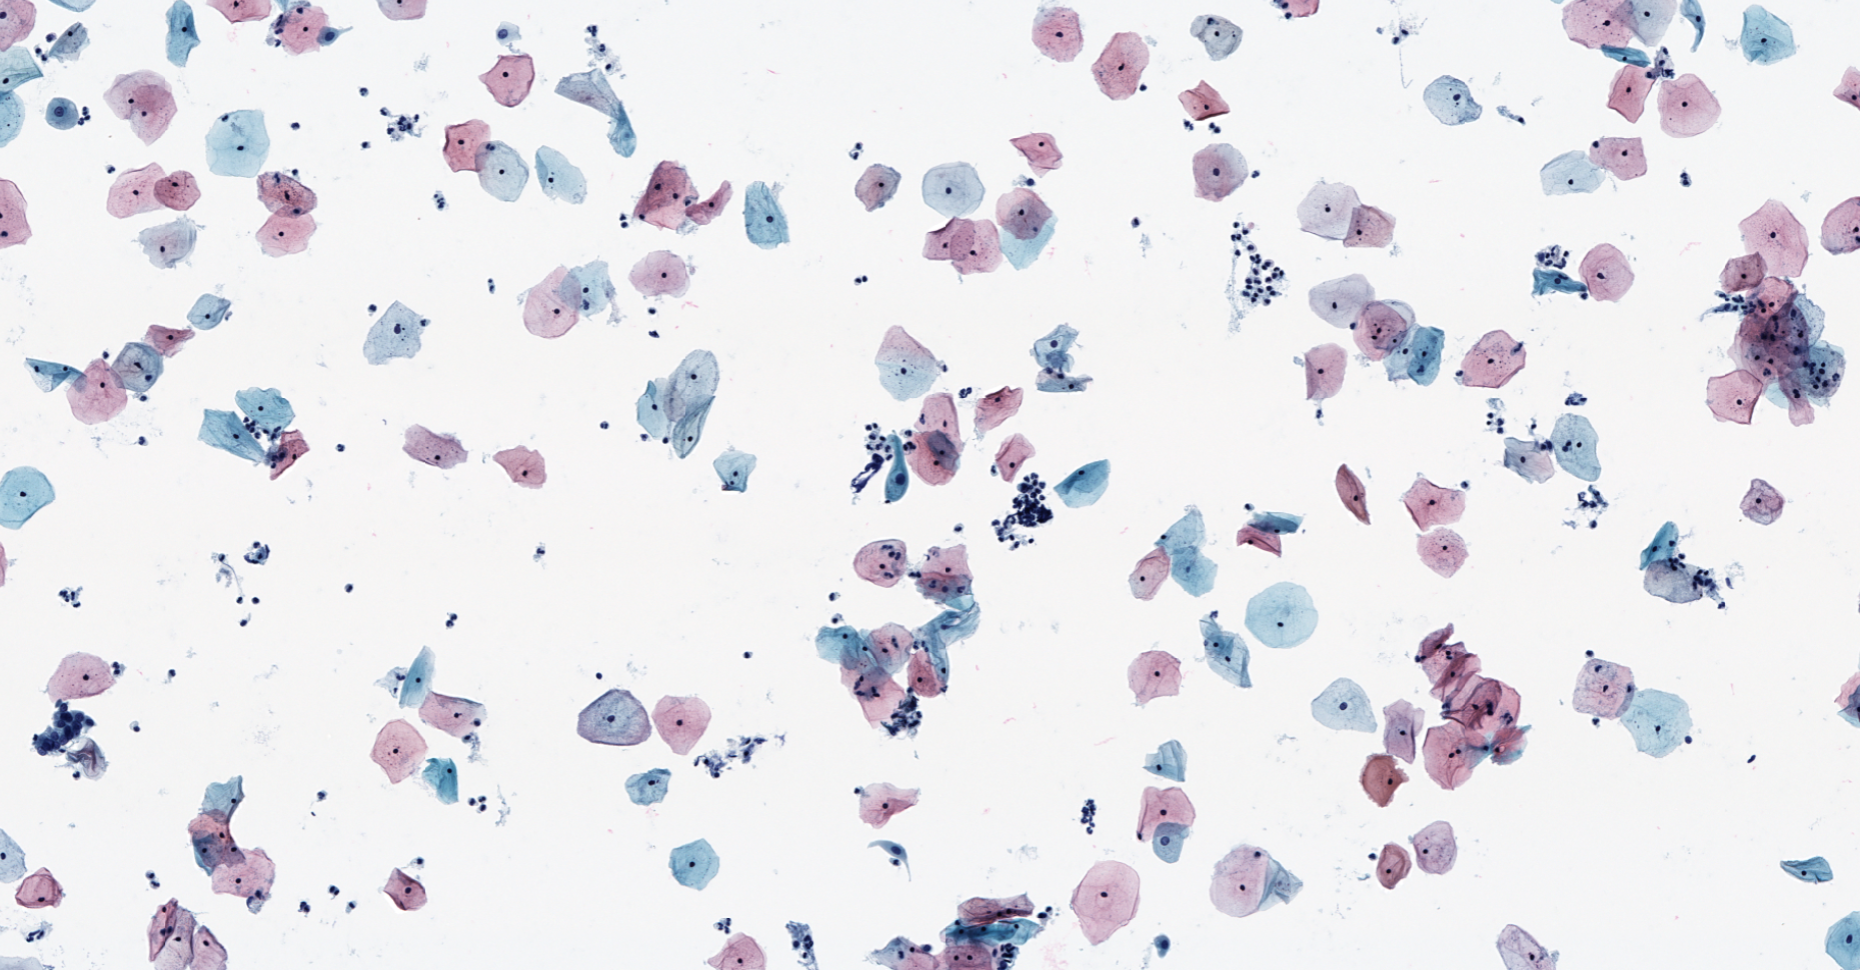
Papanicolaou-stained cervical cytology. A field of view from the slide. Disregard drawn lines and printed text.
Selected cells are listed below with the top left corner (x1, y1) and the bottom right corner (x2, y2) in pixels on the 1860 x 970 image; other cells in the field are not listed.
1. Endocervical glandular cell(s): x1=30, y1=689, x2=104, y2=772
2. Polymorphonuclear neutrophil(s): x1=415, y1=182, x2=457, y2=222
3. Polymorphonuclear neutrophil(s): x1=437, y1=598, x2=481, y2=637
4. Polymorphonuclear neutrophil(s): x1=833, y1=239, x2=883, y2=313
5. Polymorphonuclear neutrophil(s): x1=983, y1=460, x2=1071, y2=550
6. Polymorphonuclear neutrophil(s): x1=1219, y1=206, x2=1294, y2=333